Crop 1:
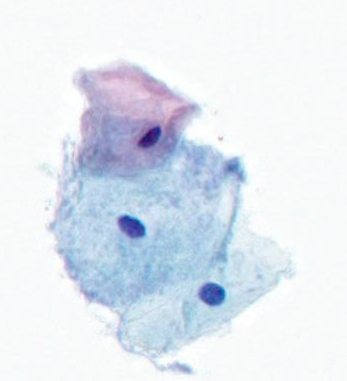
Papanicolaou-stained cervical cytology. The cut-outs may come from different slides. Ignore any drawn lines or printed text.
Finding: Gardnerella vaginalis (shift in flora suggestive of bacterial vaginosis)
Category: organism
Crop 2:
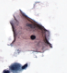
Finding: superficial squamous cell(s)
Category: normal cellular component